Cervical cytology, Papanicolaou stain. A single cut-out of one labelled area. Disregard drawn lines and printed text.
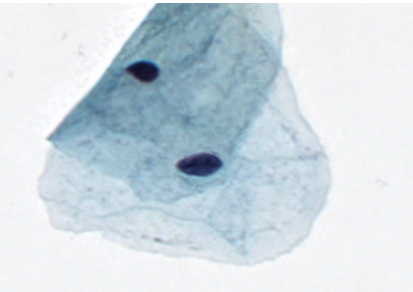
Interpretation: superficial squamous cell(s).